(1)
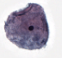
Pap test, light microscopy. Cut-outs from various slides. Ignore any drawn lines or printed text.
Finding: Gardnerella vaginalis
Category: organism
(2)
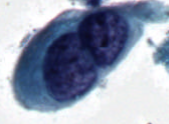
Finding: atypical glandular cells, favor neoplastic (AGC-FN)
Category: epithelial cell abnormality, glandular
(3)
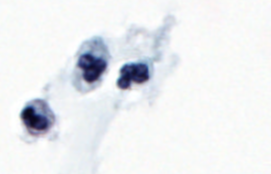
Finding: neutrophil(s)